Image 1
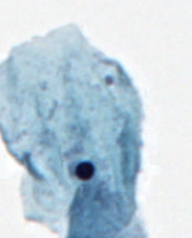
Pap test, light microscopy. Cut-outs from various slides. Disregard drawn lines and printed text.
{"finding": "superficial squamous cell(s)", "category": "normal cellular component"}
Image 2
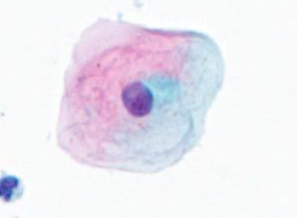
{"finding": "intermediate squamous cell(s)", "category": "normal cellular component"}
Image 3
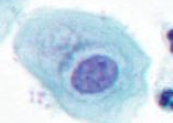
{"finding": "intermediate squamous cell(s)", "category": "normal cellular component"}